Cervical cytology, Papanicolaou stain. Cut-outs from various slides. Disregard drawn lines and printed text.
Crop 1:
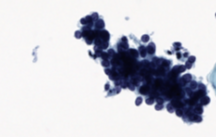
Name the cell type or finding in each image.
The finding here is high-grade squamous intraepithelial lesion (HSIL).
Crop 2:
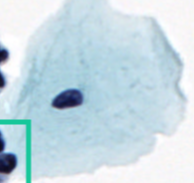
This shows intermediate squamous cell(s).
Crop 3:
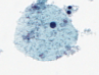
Intermediate squamous cell(s).
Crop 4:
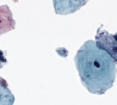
Trichomonas vaginalis. Category: organism.